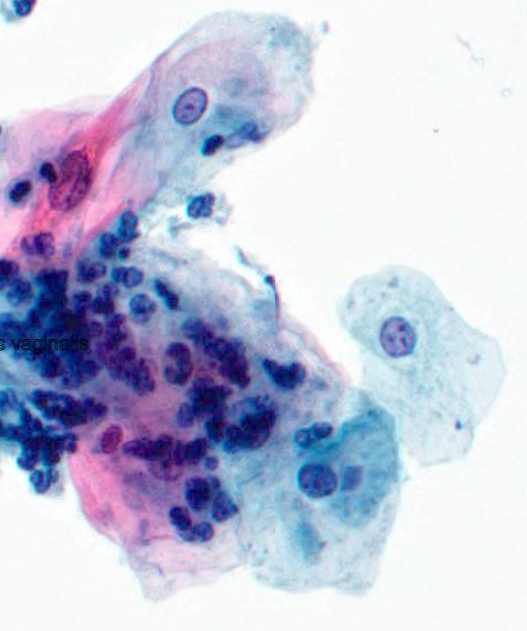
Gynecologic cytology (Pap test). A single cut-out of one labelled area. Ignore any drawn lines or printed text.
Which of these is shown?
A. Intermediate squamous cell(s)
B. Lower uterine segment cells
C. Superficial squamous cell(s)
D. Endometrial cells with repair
A. Intermediate squamous cell(s)